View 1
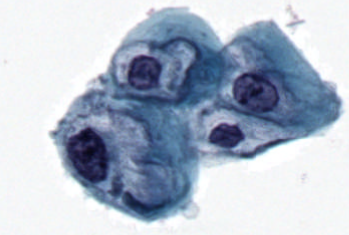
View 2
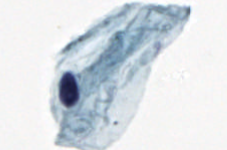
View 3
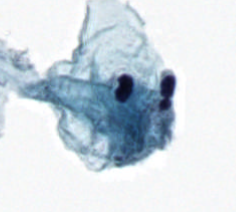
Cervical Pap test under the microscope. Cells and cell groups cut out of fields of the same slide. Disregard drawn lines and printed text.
View 1: LSIL
View 2: intermediate squamous cell(s)
View 3: superficial squamous cell(s)